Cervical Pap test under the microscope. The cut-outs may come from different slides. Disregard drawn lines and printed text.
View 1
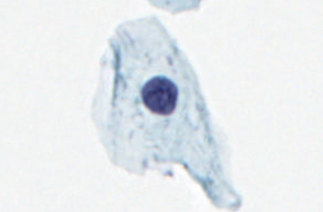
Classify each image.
Intermediate squamous cell(s).
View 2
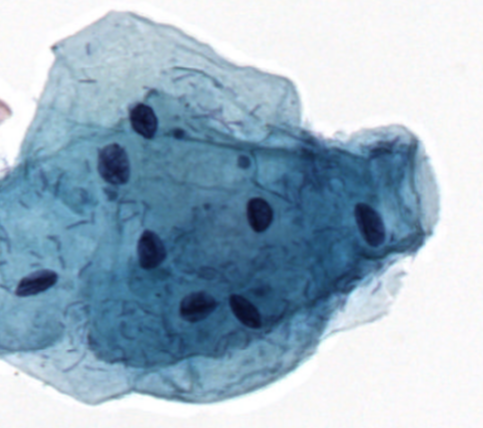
Seen here: intermediate squamous cell(s) (category: normal cellular component).
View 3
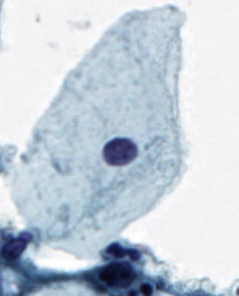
Read as intermediate squamous cell(s).
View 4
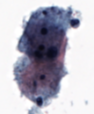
Read as Gardnerella vaginalis.
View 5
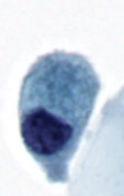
Interpretation: histiocyte(s).
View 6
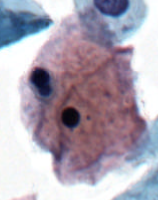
The finding here is superficial squamous cell(s).